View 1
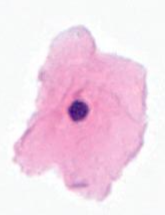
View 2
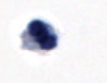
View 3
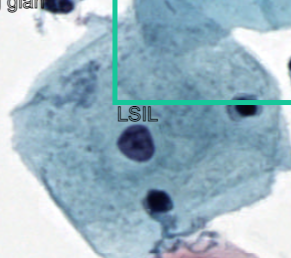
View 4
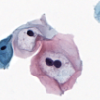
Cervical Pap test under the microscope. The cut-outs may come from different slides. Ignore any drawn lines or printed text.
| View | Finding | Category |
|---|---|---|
| 1 | superficial squamous cell(s) | normal cellular component |
| 2 | neutrophil(s) | - |
| 3 | intermediate squamous cell(s) | normal cellular component |
| 4 | low-grade squamous intraepithelial lesion (LSIL) | epithelial cell abnormality, squamous |